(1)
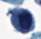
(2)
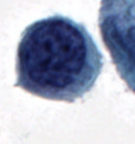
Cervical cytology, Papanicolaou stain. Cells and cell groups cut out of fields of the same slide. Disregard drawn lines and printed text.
{"image_1": "ASC-H", "image_2": "ASC-H"}